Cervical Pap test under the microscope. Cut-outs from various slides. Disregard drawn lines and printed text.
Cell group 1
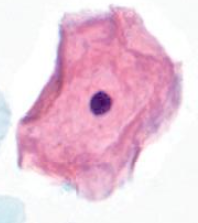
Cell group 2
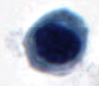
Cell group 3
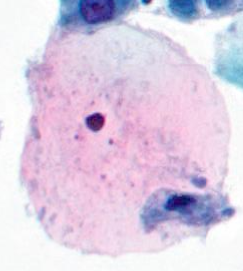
Cell group 1: superficial squamous cell(s)
Cell group 2: atypical squamous cells, cannot exclude HSIL (ASC-H)
Cell group 3: superficial squamous cell(s)